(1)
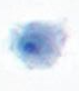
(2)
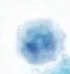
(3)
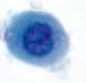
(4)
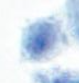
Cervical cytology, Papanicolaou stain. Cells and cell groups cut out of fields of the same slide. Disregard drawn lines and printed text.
Image 1: Trichomonas vaginalis
Image 2: Trichomonas vaginalis
Image 3: parabasal cell(s)
Image 4: Trichomonas vaginalis